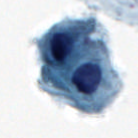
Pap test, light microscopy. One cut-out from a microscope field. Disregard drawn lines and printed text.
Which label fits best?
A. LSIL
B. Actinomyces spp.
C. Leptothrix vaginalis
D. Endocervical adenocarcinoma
A. LSIL